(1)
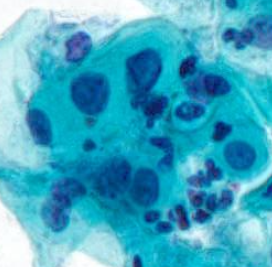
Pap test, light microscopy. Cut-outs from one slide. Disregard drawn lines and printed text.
{"finding": "squamous metaplasia", "category": "non-neoplastic finding"}
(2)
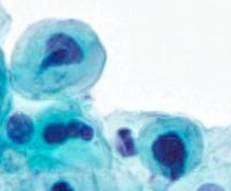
{"finding": "ASC-H", "category": "epithelial cell abnormality, squamous"}